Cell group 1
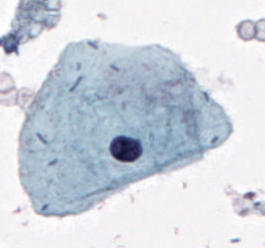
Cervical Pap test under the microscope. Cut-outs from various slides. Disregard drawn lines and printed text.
This shows intermediate squamous cell(s).
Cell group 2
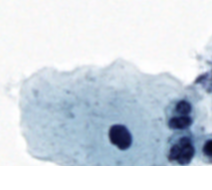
Intermediate squamous cell(s).
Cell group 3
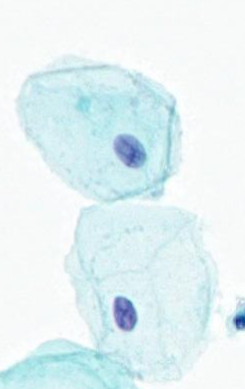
Intermediate squamous cell(s).
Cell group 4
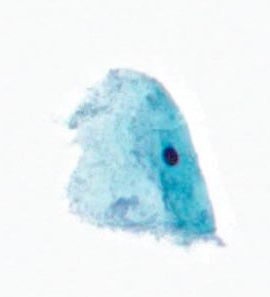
The finding here is superficial squamous cell(s).
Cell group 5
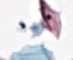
Trichomonas vaginalis.
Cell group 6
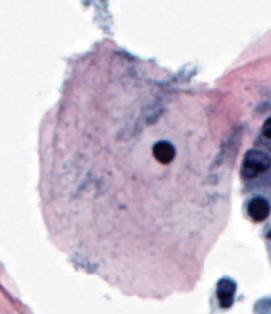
Superficial squamous cell(s).
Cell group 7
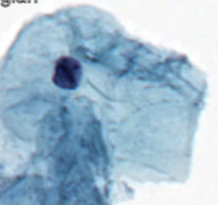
This shows intermediate squamous cell(s).
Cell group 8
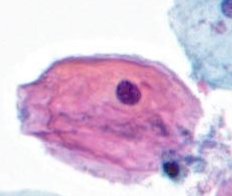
This shows superficial squamous cell(s).